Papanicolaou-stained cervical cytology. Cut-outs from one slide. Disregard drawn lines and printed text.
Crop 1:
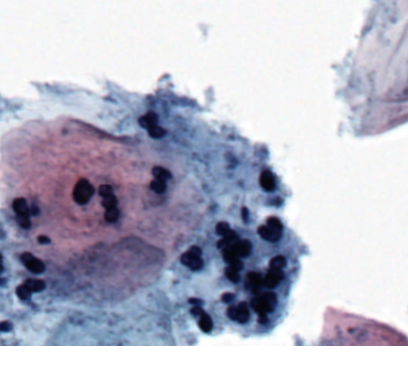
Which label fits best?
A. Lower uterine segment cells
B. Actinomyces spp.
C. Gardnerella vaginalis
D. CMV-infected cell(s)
C. Gardnerella vaginalis
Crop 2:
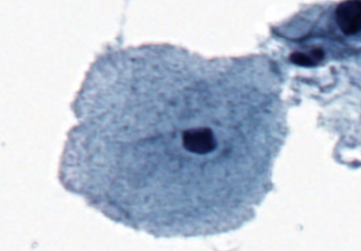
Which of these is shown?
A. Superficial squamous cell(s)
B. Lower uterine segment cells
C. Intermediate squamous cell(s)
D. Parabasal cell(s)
A. Superficial squamous cell(s)
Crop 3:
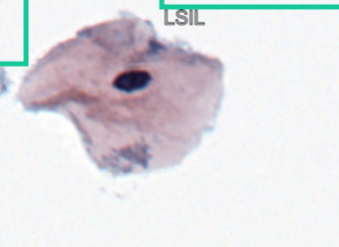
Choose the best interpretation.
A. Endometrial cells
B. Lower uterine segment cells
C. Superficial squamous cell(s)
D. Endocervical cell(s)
C. Superficial squamous cell(s)